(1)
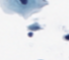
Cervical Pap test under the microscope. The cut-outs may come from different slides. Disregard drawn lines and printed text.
The finding here is Trichomonas vaginalis.
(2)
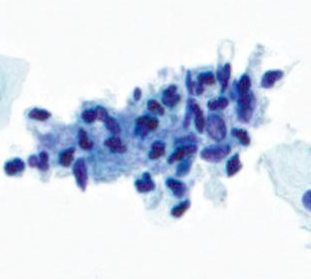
Polymorphonuclear neutrophil(s).
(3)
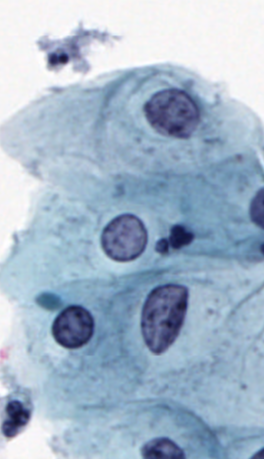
Read as ASC-US.